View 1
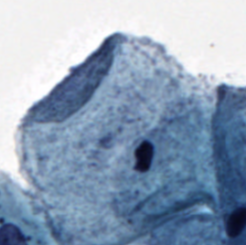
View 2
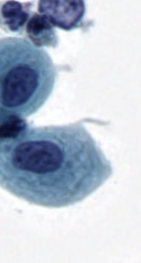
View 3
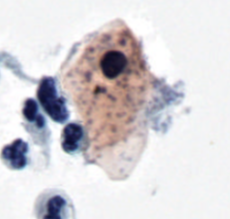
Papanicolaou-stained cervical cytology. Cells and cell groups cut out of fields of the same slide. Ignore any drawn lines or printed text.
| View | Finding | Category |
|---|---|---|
| 1 | superficial squamous cell(s) | normal cellular component |
| 2 | squamous metaplasia | non-neoplastic finding |
| 3 | keratotic change | non-neoplastic finding |